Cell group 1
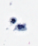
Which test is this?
Gynecologic cytology (Pap test).
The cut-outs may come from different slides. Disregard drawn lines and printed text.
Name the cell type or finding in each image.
Interpretation: neutrophil(s).
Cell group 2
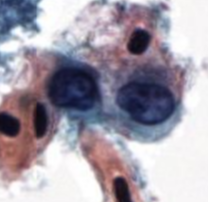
Interpretation: squamous cell carcinoma (SCC).
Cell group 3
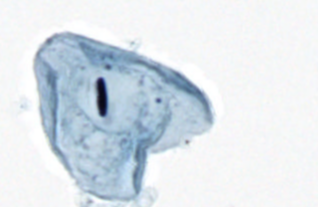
Superficial squamous cell(s).
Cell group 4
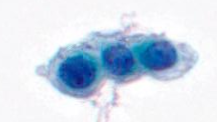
Seen here: high-grade squamous intraepithelial lesion (HSIL) (category: epithelial cell abnormality, squamous).
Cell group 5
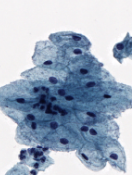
Interpretation: intermediate squamous cell(s).